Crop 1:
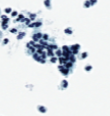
Papanicolaou-stained cervical cytology.
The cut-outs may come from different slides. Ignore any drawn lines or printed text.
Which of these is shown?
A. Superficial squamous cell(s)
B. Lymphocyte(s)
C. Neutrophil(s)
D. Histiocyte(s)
C. Neutrophil(s)
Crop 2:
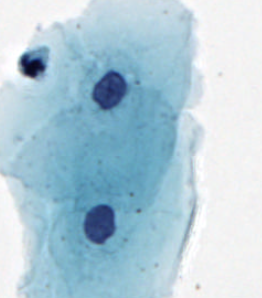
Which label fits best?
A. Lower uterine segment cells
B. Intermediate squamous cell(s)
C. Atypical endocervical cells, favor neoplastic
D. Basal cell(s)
B. Intermediate squamous cell(s)